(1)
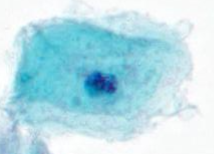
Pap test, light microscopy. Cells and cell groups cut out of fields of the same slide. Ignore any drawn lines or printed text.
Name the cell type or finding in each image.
Seen here: superficial squamous cell(s) (category: normal cellular component).
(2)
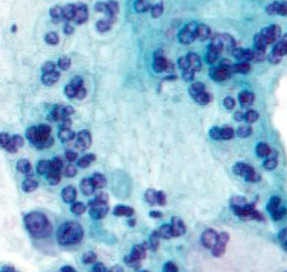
This shows polymorphonuclear neutrophil(s).
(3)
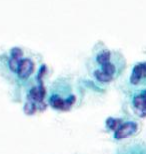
The finding here is polymorphonuclear neutrophil(s).
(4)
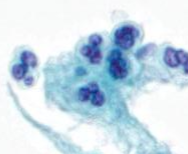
This shows polymorphonuclear neutrophil(s).
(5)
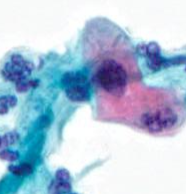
Interpretation: polymorphonuclear neutrophil(s).
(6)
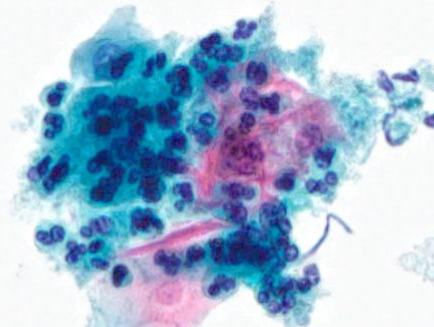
The finding here is polymorphonuclear neutrophil(s).